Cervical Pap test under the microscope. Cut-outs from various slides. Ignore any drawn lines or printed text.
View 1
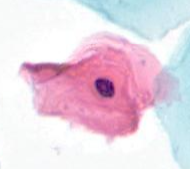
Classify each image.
Superficial squamous cell(s).
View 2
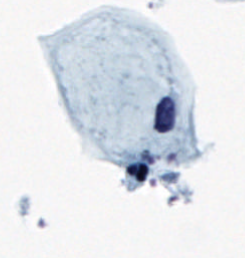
Intermediate squamous cell(s). Category: normal cellular component.
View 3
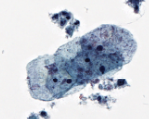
Superficial squamous cell(s). Category: normal cellular component.
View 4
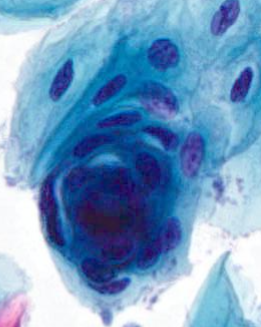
This shows low-grade squamous intraepithelial lesion (LSIL).